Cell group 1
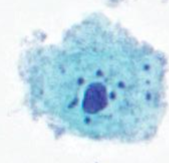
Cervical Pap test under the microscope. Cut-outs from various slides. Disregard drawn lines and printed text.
{"finding": "ASC-US", "category": "epithelial cell abnormality, squamous"}
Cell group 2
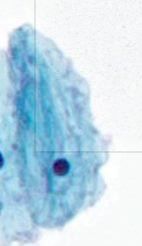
{"finding": "superficial squamous cell(s)", "category": "normal cellular component"}
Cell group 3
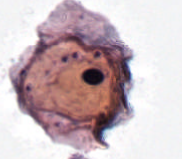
{"finding": "superficial squamous cell(s)", "category": "normal cellular component"}
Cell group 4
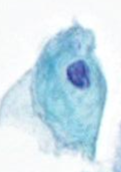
{"finding": "intermediate squamous cell(s)", "category": "normal cellular component"}
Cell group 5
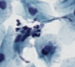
{"finding": "Candida spp.", "category": "organism"}